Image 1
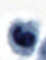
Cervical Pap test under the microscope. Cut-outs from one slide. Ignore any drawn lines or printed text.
Finding: neutrophil(s)
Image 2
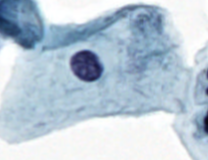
Finding: intermediate squamous cell(s)
Category: normal cellular component
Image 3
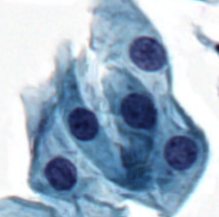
Finding: endocervical glandular cell(s)
Category: normal cellular component
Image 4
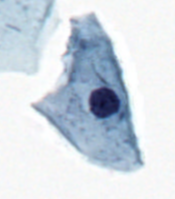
Finding: intermediate squamous cell(s)
Category: normal cellular component
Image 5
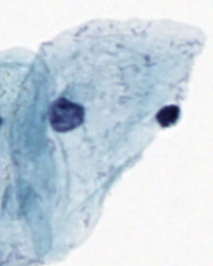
Finding: intermediate squamous cell(s)
Category: normal cellular component